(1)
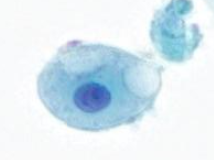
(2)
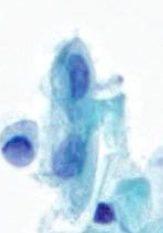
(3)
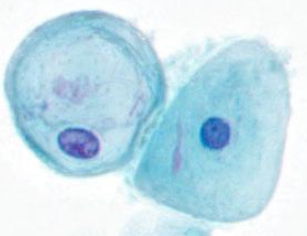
Gynecologic cytology (Pap test).
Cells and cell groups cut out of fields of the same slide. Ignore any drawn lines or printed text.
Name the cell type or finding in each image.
Image 1: intermediate squamous cell(s)
Image 2: squamous metaplasia
Image 3: intermediate squamous cell(s)